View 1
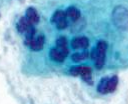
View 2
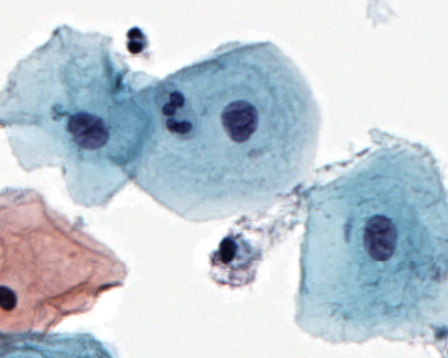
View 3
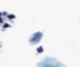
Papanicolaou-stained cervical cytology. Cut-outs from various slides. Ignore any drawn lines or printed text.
View 1: neutrophil(s)
View 2: intermediate squamous cell(s)
View 3: Trichomonas vaginalis